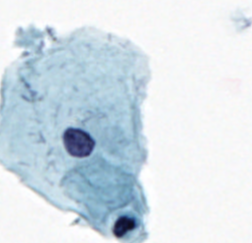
Pap test, light microscopy.
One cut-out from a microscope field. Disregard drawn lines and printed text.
Intermediate squamous cell(s).